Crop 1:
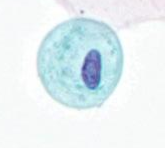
Cervical Pap test under the microscope.
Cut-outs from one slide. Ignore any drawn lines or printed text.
Read as parabasal cell(s).
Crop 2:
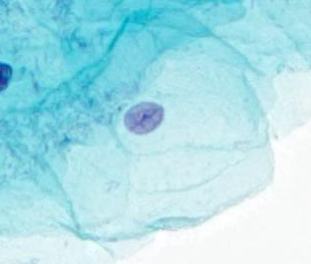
The finding here is intermediate squamous cell(s).